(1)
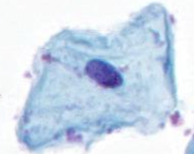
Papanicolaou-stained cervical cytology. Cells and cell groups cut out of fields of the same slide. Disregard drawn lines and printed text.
Finding: intermediate squamous cell(s)
Category: normal cellular component
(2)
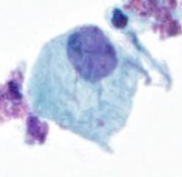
Finding: ASC-US
Category: epithelial cell abnormality, squamous
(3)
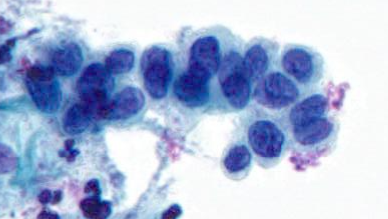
Finding: high-grade squamous intraepithelial lesion (HSIL)
Category: epithelial cell abnormality, squamous
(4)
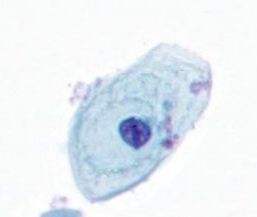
Finding: intermediate squamous cell(s)
Category: normal cellular component